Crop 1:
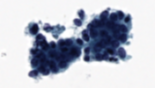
Cervical Pap test under the microscope.
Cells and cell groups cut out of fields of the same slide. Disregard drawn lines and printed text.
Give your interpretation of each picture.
Read as endocervical glandular cell(s).
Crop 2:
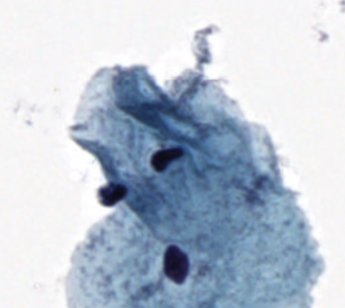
Superficial squamous cell(s). Category: normal cellular component.
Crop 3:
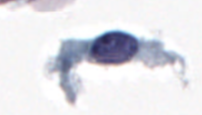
Seen here: endocervical glandular cell(s) (category: normal cellular component).
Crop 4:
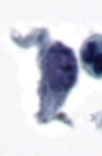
Interpretation: endocervical glandular cell(s).
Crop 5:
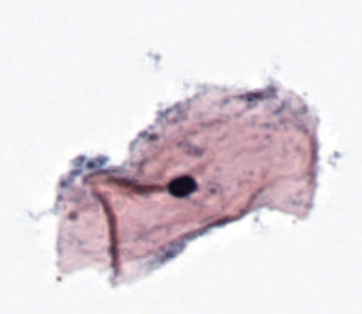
Superficial squamous cell(s).